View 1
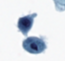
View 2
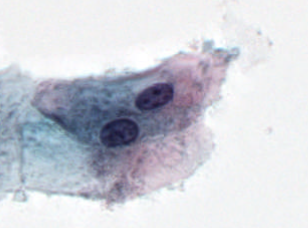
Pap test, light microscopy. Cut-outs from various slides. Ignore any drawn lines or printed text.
View 1: squamous metaplasia
View 2: intermediate squamous cell(s)